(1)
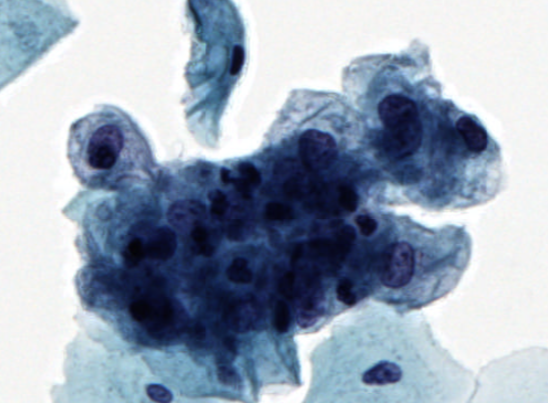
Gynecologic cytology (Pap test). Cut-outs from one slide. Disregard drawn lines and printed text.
Seen here: parabasal cell(s) (category: normal cellular component).
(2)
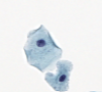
Intermediate squamous cell(s). Category: normal cellular component.
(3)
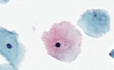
Interpretation: superficial squamous cell(s).
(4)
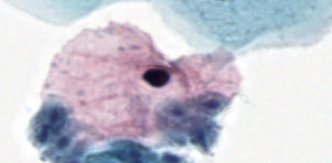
Seen here: superficial squamous cell(s) (category: normal cellular component).
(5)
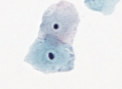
This shows superficial squamous cell(s).